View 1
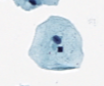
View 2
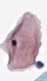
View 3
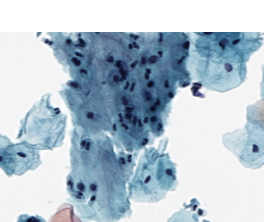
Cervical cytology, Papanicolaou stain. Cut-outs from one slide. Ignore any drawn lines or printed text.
View 1: intermediate squamous cell(s)
View 2: superficial squamous cell(s)
View 3: intermediate squamous cell(s)